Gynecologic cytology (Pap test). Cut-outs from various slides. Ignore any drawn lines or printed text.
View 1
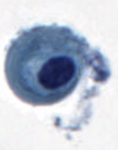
Interpretation: parabasal cell(s).
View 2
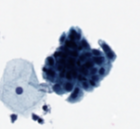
This shows parabasal cell(s).